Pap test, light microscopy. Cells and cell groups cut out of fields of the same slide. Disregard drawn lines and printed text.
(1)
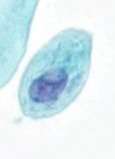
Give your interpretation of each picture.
The finding here is squamous metaplasia.
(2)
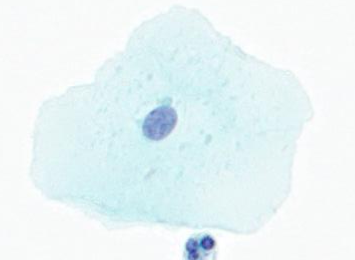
Interpretation: intermediate squamous cell(s).
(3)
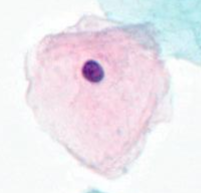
Superficial squamous cell(s). Category: normal cellular component.
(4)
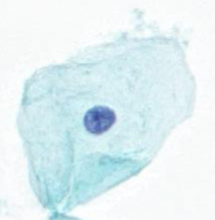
Read as intermediate squamous cell(s).
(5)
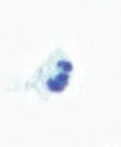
Polymorphonuclear neutrophil(s).
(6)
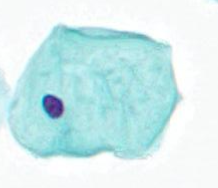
Superficial squamous cell(s). Category: normal cellular component.